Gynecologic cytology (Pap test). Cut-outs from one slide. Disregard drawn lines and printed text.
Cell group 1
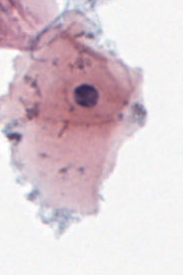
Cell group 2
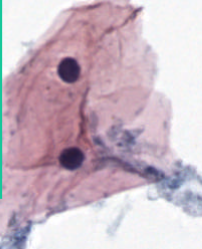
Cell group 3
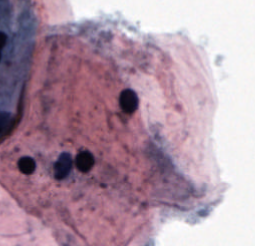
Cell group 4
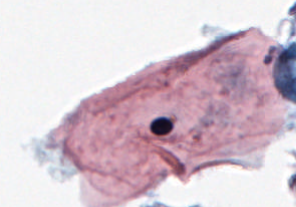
Cell group 1: superficial squamous cell(s)
Cell group 2: superficial squamous cell(s)
Cell group 3: superficial squamous cell(s)
Cell group 4: superficial squamous cell(s)